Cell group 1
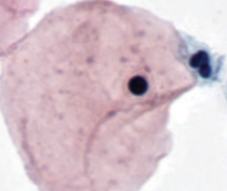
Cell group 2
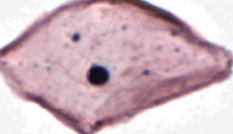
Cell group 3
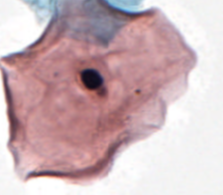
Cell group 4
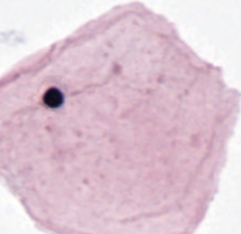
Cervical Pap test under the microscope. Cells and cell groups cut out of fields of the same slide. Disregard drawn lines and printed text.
Cell group 1: superficial squamous cell(s)
Cell group 2: superficial squamous cell(s)
Cell group 3: superficial squamous cell(s)
Cell group 4: superficial squamous cell(s)